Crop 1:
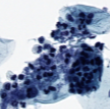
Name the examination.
Pap test, light microscopy.
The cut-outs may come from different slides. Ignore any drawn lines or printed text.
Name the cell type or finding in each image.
Read as neutrophil(s).
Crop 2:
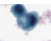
The finding here is basal cell(s).
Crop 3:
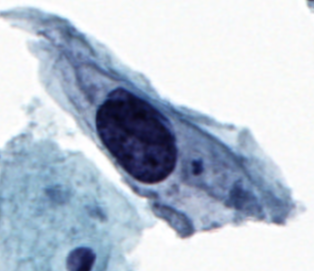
HSIL. Category: epithelial cell abnormality, squamous.
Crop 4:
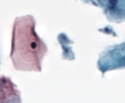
Trichomonas vaginalis.
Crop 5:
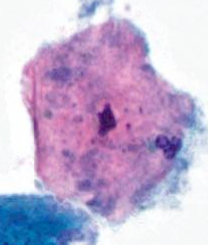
This shows Gardnerella vaginalis (shift in flora suggestive of bacterial vaginosis).